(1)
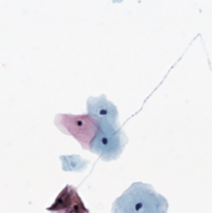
Pap test, light microscopy.
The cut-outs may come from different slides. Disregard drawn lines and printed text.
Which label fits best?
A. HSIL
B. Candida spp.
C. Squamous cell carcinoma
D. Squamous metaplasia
B. Candida spp.
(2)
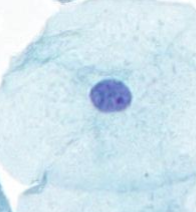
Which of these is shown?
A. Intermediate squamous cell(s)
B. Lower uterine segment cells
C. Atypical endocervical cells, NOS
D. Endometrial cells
A. Intermediate squamous cell(s)